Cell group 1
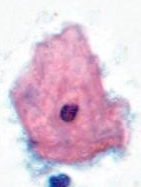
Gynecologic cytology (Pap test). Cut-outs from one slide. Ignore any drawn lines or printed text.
Finding: Gardnerella vaginalis
Category: organism
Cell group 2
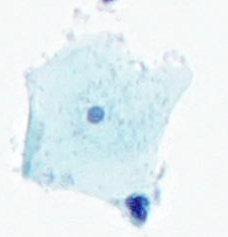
Finding: superficial squamous cell(s)
Category: normal cellular component